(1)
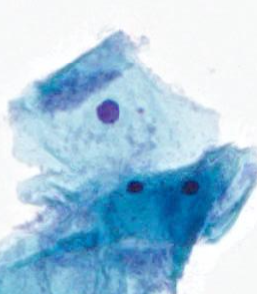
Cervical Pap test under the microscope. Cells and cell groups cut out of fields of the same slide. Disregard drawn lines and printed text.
{"finding": "Gardnerella vaginalis", "category": "organism"}
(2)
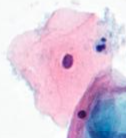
{"finding": "superficial squamous cell(s)", "category": "normal cellular component"}
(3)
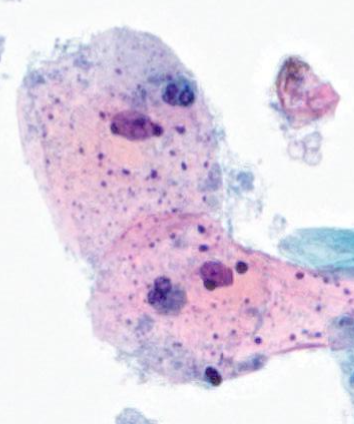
{"finding": "superficial squamous cell(s)", "category": "normal cellular component"}
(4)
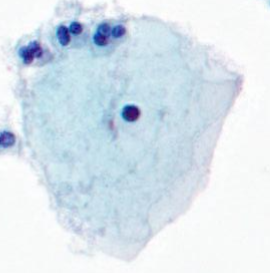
{"finding": "superficial squamous cell(s)", "category": "normal cellular component"}